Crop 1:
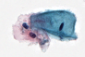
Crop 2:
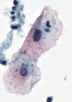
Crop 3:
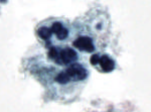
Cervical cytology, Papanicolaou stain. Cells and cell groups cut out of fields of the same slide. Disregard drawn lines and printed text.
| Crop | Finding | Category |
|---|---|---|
| 1 | superficial squamous cell(s) | normal cellular component |
| 2 | intermediate squamous cell(s) | normal cellular component |
| 3 | neutrophil(s) | - |